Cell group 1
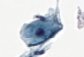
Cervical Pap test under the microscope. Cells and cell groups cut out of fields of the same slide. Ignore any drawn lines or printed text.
This shows intermediate squamous cell(s).
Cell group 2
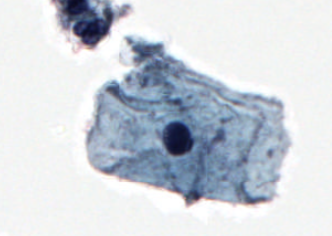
Intermediate squamous cell(s).
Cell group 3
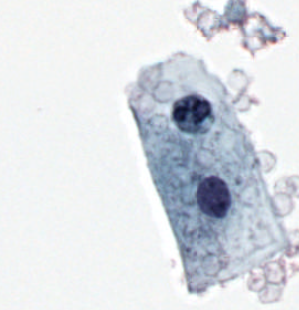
This shows intermediate squamous cell(s).